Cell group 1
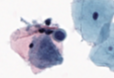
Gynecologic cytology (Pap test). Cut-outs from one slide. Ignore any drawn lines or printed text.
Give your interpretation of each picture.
Seen here: atypical squamous cells, cannot exclude HSIL (ASC-H) (category: epithelial cell abnormality, squamous).
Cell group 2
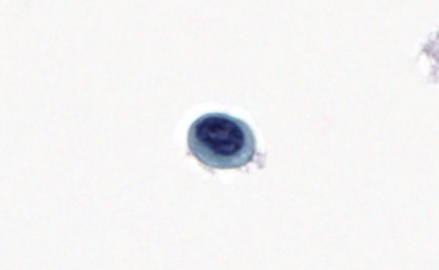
Seen here: atypical squamous cells, cannot exclude HSIL (ASC-H) (category: epithelial cell abnormality, squamous).
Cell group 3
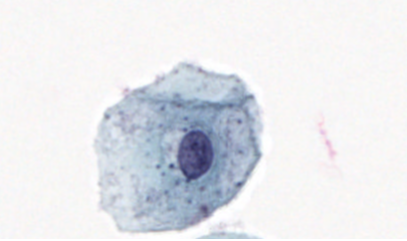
Read as atypical squamous cells of undetermined significance (ASC-US).
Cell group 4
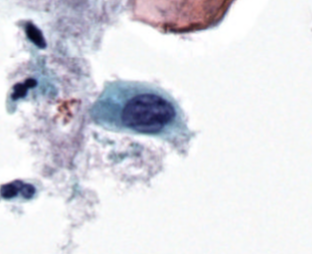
Interpretation: high-grade squamous intraepithelial lesion (HSIL).
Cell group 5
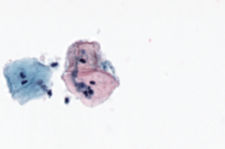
Superficial squamous cell(s). Category: normal cellular component.
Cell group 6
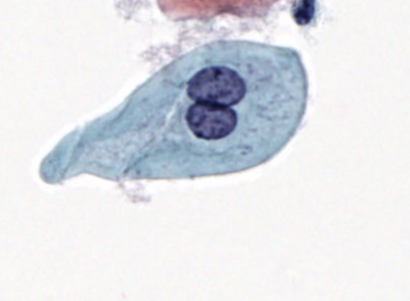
Interpretation: low-grade squamous intraepithelial lesion (LSIL).